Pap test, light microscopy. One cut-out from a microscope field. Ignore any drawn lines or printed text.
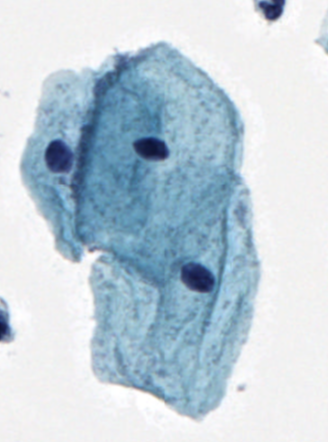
Intermediate squamous cell(s). Category: normal cellular component.